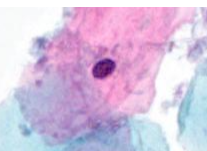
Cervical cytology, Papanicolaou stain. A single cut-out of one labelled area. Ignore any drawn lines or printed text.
Seen here: superficial squamous cell(s) (category: normal cellular component).